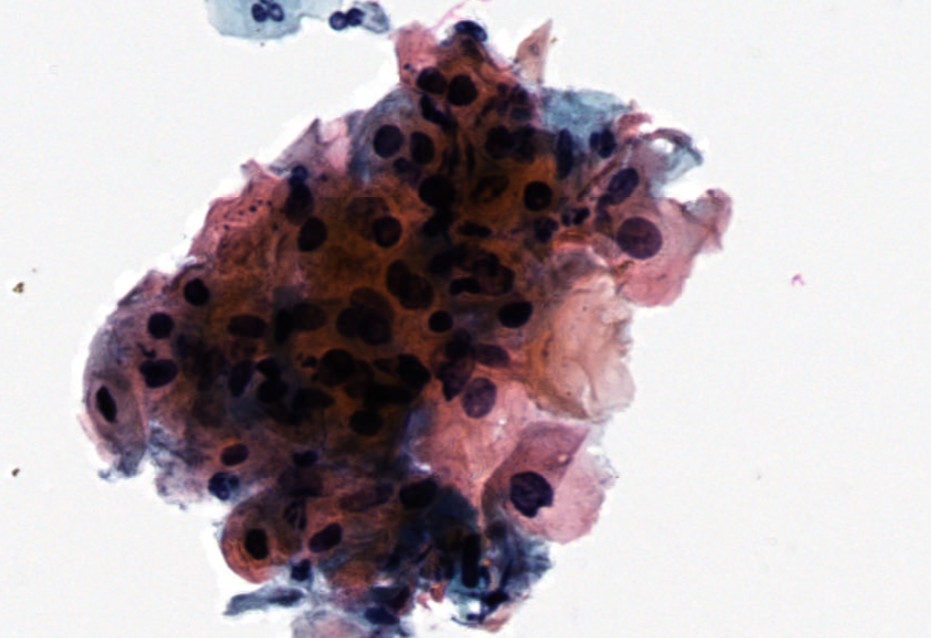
Pap test, light microscopy.
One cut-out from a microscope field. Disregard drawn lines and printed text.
Interpretation: ASC-US.